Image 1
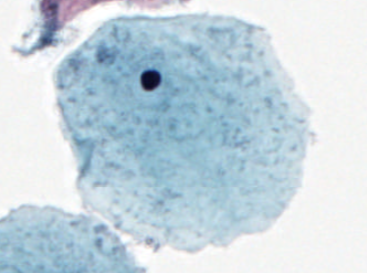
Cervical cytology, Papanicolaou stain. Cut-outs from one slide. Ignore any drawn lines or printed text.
{"finding": "superficial squamous cell(s)", "category": "normal cellular component"}
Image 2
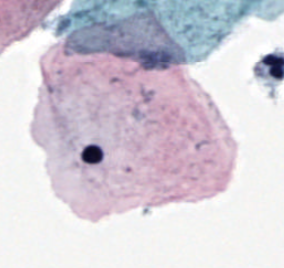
{"finding": "superficial squamous cell(s)", "category": "normal cellular component"}
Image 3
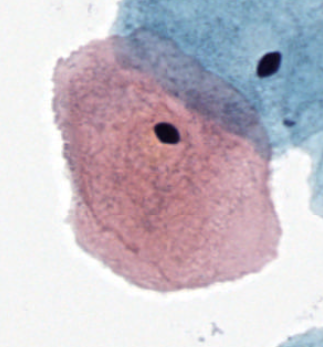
{"finding": "superficial squamous cell(s)", "category": "normal cellular component"}
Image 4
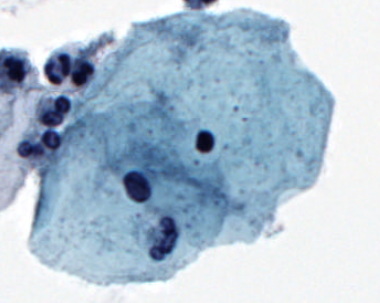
{"finding": "intermediate squamous cell(s)", "category": "normal cellular component"}
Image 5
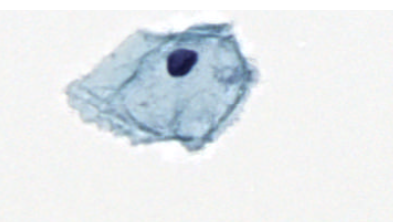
{"finding": "intermediate squamous cell(s)", "category": "normal cellular component"}